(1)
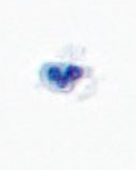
Cervical cytology, Papanicolaou stain.
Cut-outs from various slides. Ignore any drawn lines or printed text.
Interpretation: polymorphonuclear neutrophil(s).
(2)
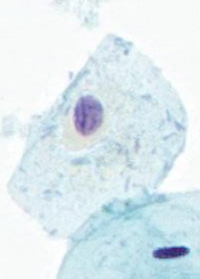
This shows intermediate squamous cell(s).
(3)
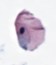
The finding here is superficial squamous cell(s).